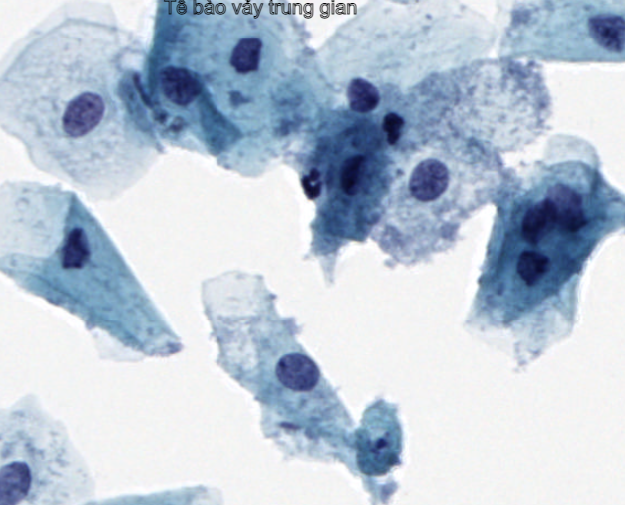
Cervical Pap test under the microscope.
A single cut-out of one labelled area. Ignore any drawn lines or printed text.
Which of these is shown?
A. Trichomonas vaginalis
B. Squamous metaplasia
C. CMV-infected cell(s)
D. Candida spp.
D. Candida spp.